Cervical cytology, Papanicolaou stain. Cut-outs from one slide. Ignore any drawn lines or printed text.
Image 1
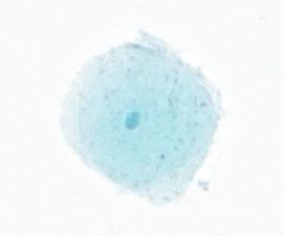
Read as superficial squamous cell(s).
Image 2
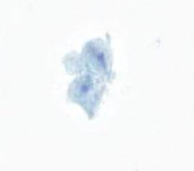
Seen here: Trichomonas vaginalis (category: organism).
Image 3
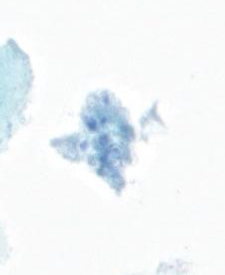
This shows Trichomonas vaginalis.
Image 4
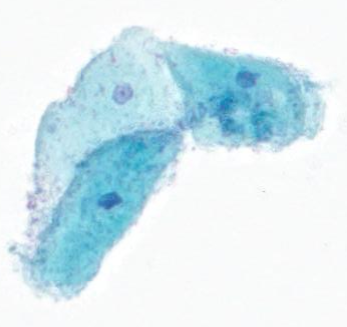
Seen here: Trichomonas vaginalis (category: organism).
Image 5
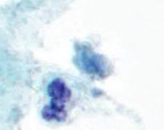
Trichomonas vaginalis. Category: organism.